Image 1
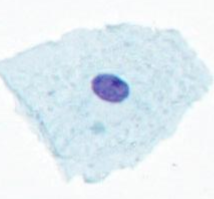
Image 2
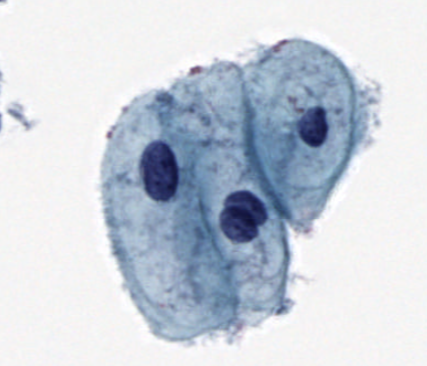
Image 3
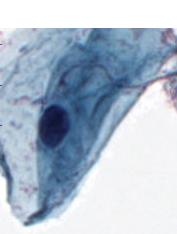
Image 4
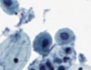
Cervical cytology, Papanicolaou stain.
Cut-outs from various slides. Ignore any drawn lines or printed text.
Image 1: intermediate squamous cell(s)
Image 2: low-grade squamous intraepithelial lesion (LSIL)
Image 3: intermediate squamous cell(s)
Image 4: squamous metaplasia